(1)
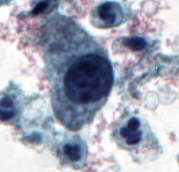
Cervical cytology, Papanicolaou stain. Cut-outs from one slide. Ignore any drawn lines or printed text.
Seen here: low-grade squamous intraepithelial lesion (LSIL) (category: epithelial cell abnormality, squamous).
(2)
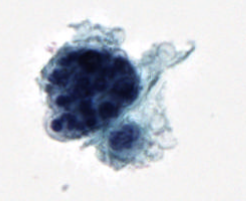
This shows high-grade squamous intraepithelial lesion (HSIL).
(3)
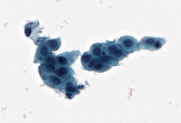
Interpretation: squamous metaplasia.
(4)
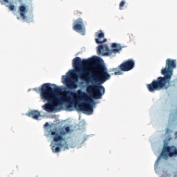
High-grade squamous intraepithelial lesion (HSIL). Category: epithelial cell abnormality, squamous.
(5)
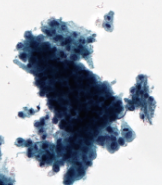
This shows high-grade squamous intraepithelial lesion (HSIL).
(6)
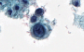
Read as high-grade squamous intraepithelial lesion (HSIL).